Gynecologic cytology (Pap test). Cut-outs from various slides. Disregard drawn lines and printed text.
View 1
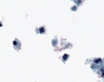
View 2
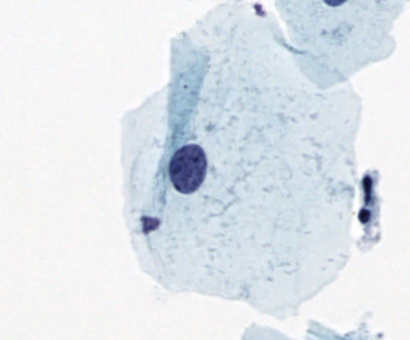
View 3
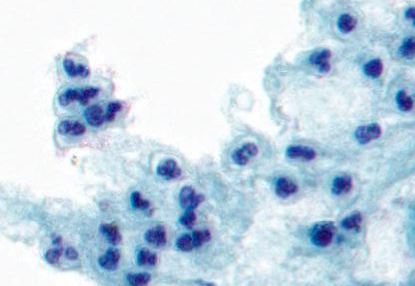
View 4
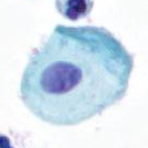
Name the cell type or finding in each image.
View 1: Trichomonas vaginalis
View 2: intermediate squamous cell(s)
View 3: polymorphonuclear neutrophil(s)
View 4: parabasal cell(s)